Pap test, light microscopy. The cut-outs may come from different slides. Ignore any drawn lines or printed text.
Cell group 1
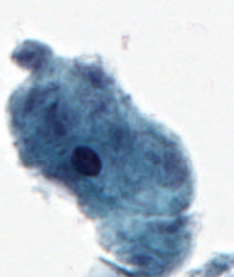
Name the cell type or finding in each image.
Seen here: intermediate squamous cell(s) (category: normal cellular component).
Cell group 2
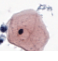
Superficial squamous cell(s).
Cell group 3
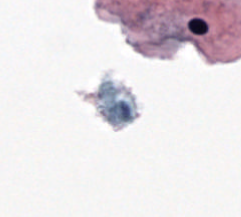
The finding here is Trichomonas vaginalis.
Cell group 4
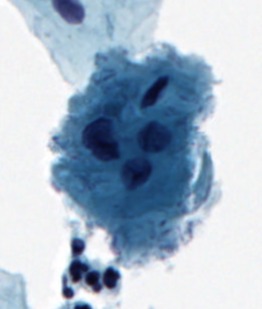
This shows squamous metaplasia.
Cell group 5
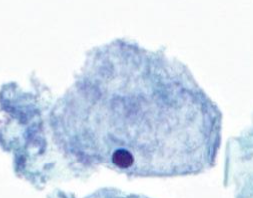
The finding here is shift in flora suggestive of bacterial vaginosis.
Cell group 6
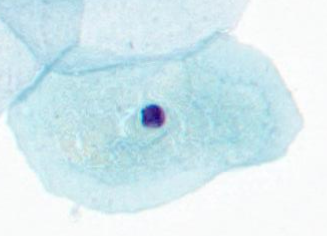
Superficial squamous cell(s). Category: normal cellular component.
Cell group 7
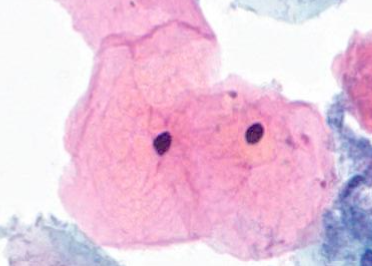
Interpretation: superficial squamous cell(s).
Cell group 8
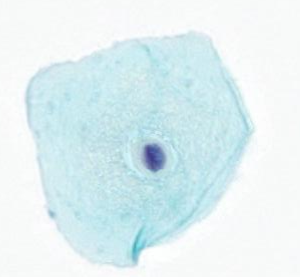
Seen here: intermediate squamous cell(s) (category: normal cellular component).